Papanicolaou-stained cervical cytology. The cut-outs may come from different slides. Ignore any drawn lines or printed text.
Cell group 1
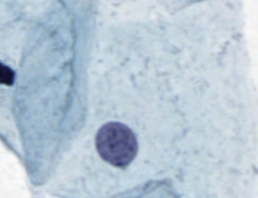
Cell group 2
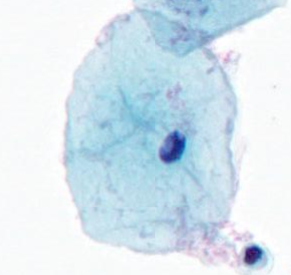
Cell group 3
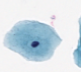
Cell group 1: intermediate squamous cell(s)
Cell group 2: superficial squamous cell(s)
Cell group 3: intermediate squamous cell(s)